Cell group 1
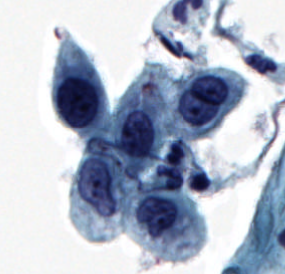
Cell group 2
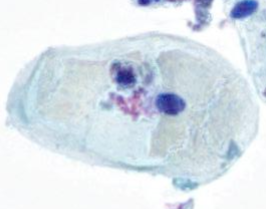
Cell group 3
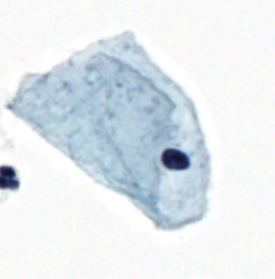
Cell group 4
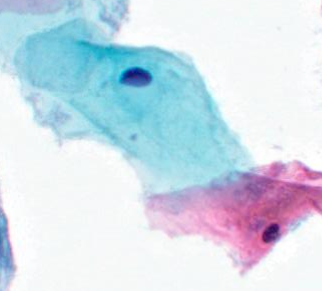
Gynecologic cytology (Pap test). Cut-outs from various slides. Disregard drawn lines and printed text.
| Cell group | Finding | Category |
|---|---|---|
| 1 | HSIL | epithelial cell abnormality, squamous |
| 2 | intermediate squamous cell(s) | normal cellular component |
| 3 | superficial squamous cell(s) | normal cellular component |
| 4 | superficial squamous cell(s) | normal cellular component |